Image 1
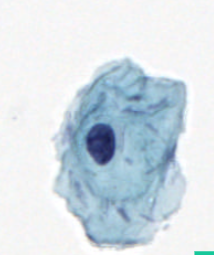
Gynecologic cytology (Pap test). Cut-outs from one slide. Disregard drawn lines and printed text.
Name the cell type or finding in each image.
Seen here: intermediate squamous cell(s) (category: normal cellular component).
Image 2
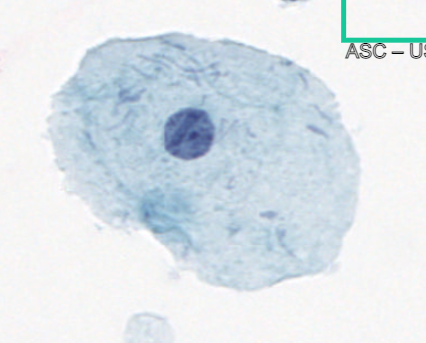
Intermediate squamous cell(s). Category: normal cellular component.
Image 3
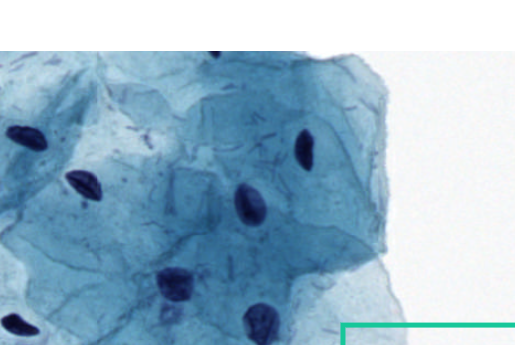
Intermediate squamous cell(s).
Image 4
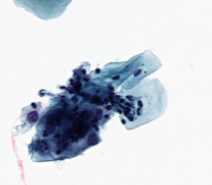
This shows ASC-H.